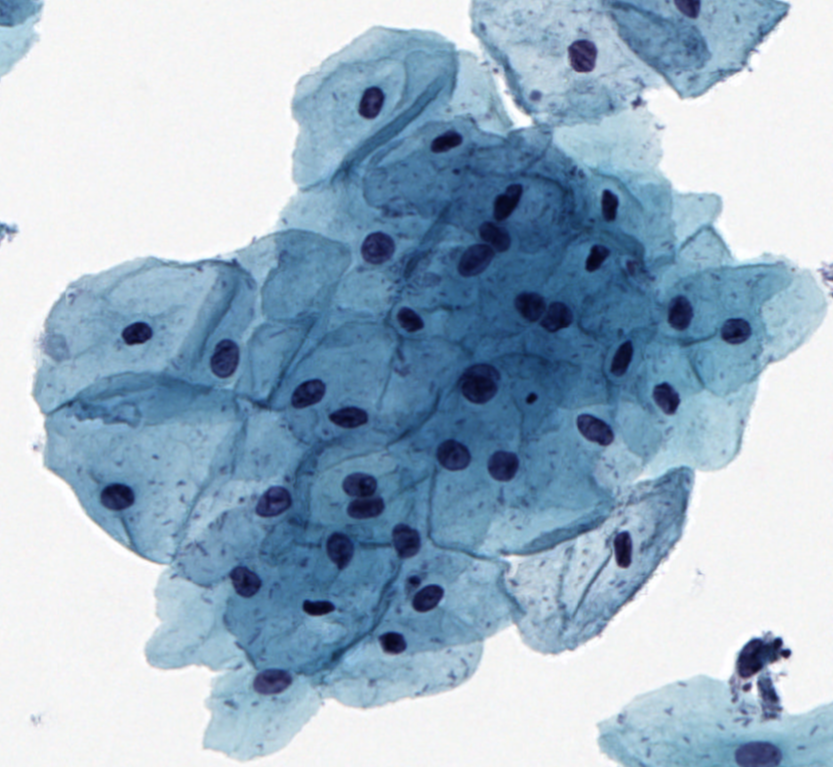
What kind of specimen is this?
Cervical Pap test under the microscope.
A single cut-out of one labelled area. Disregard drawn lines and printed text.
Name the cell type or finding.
Intermediate squamous cell(s).